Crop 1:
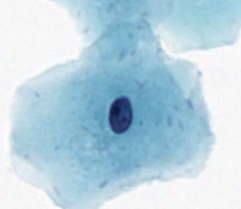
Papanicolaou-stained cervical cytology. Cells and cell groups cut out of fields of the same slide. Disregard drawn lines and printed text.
Read as intermediate squamous cell(s).
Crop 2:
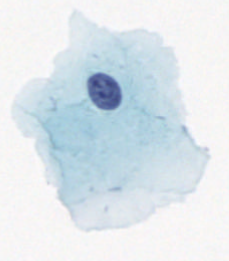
Seen here: intermediate squamous cell(s) (category: normal cellular component).
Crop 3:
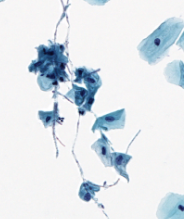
Candida spp.
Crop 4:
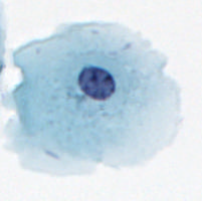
This shows intermediate squamous cell(s).
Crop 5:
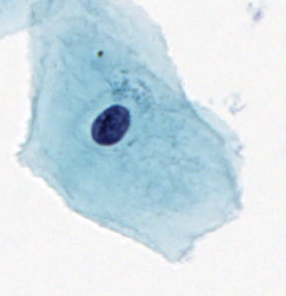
Intermediate squamous cell(s). Category: normal cellular component.
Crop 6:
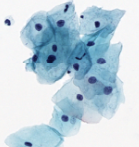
Interpretation: intermediate squamous cell(s).
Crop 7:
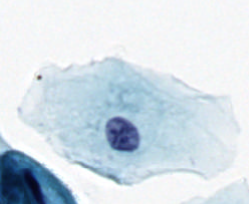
Intermediate squamous cell(s).
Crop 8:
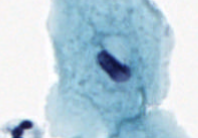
Intermediate squamous cell(s). Category: normal cellular component.